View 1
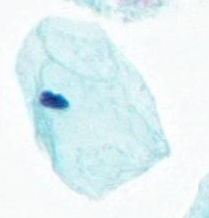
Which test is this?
Cervical Pap test under the microscope.
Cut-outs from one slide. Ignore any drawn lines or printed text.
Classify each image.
The finding here is superficial squamous cell(s).
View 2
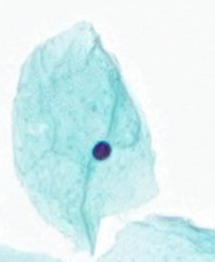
Interpretation: superficial squamous cell(s).
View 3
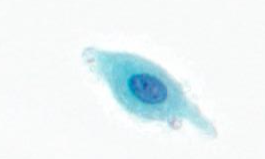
Seen here: squamous metaplasia (category: non-neoplastic finding).
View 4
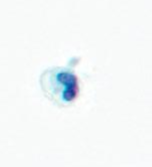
The finding here is neutrophil(s).
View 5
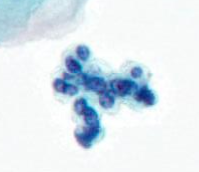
Read as neutrophil(s).